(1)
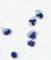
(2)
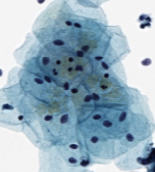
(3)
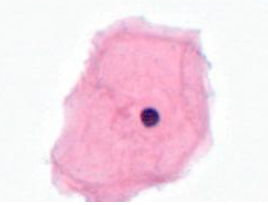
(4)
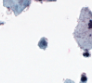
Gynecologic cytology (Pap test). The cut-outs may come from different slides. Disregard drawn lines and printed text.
Image 1: neutrophil(s)
Image 2: intermediate squamous cell(s)
Image 3: superficial squamous cell(s)
Image 4: Trichomonas vaginalis